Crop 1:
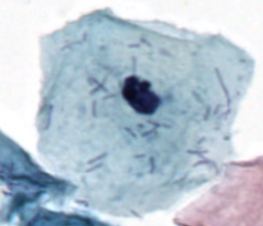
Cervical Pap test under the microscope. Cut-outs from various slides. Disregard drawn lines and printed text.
{"finding": "intermediate squamous cell(s)", "category": "normal cellular component"}
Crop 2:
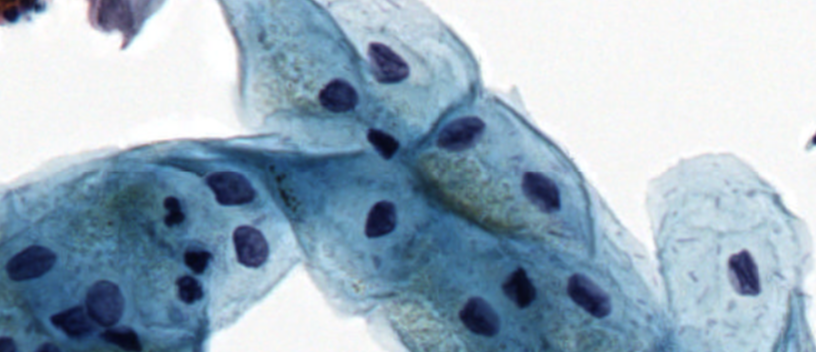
{"finding": "intermediate squamous cell(s)", "category": "normal cellular component"}
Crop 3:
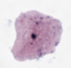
{"finding": "superficial squamous cell(s)", "category": "normal cellular component"}